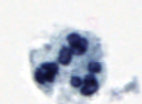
Gynecologic cytology (Pap test).
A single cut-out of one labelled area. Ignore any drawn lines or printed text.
Finding: polymorphonuclear neutrophil(s)